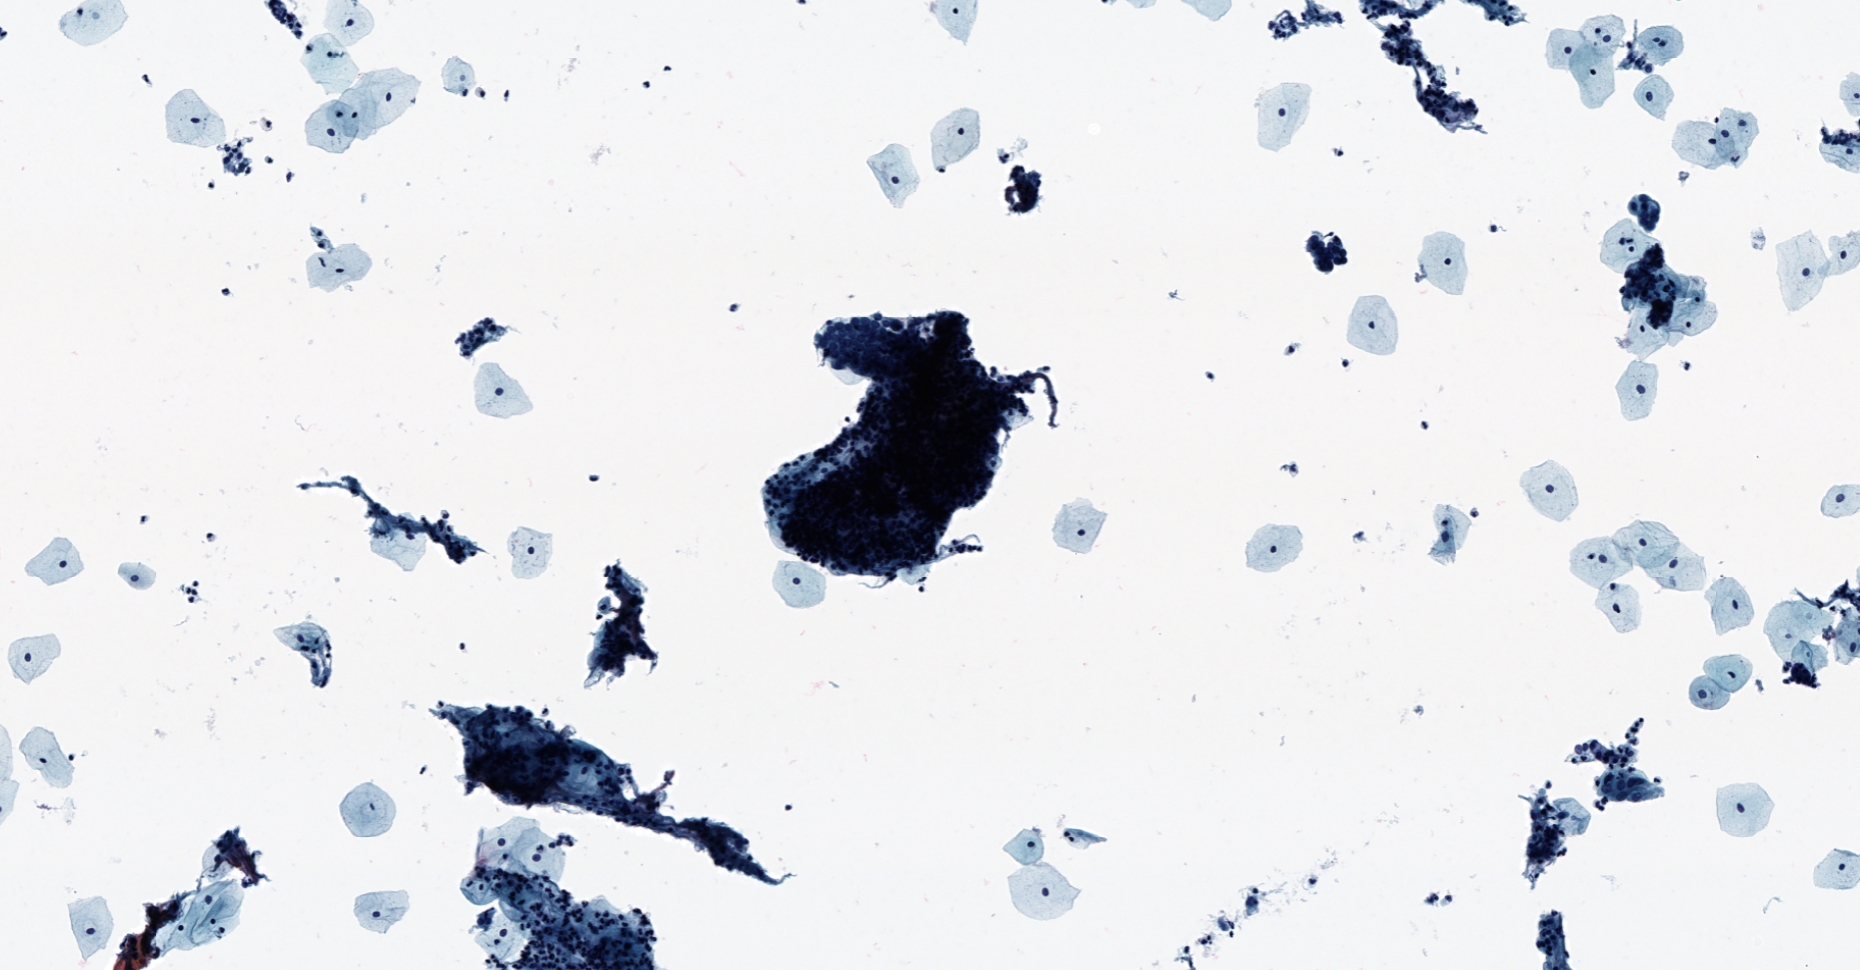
Cervical cytology, Papanicolaou stain.
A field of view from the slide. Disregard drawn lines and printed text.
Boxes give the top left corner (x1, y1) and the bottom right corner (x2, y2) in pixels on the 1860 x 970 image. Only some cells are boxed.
Neutrophil(s) at x1=215, y1=131, x2=305, y2=195
Neutrophil(s) at x1=443, y1=296, x2=531, y2=368
Neutrophil(s) at x1=574, y1=463, x2=620, y2=498
Neutrophil(s) at x1=635, y1=53, x2=701, y2=100
Neutrophil(s) at x1=1274, y1=340, x2=1355, y2=388
Endocervical glandular cell(s) at x1=1288, y1=219, x2=1365, y2=279
Neutrophil(s) at x1=1415, y1=411, x2=1449, y2=445
Neutrophil(s) at x1=1416, y1=871, x2=1476, y2=925
Squamous metaplasia at x1=1615, y1=185, x2=1679, y2=240